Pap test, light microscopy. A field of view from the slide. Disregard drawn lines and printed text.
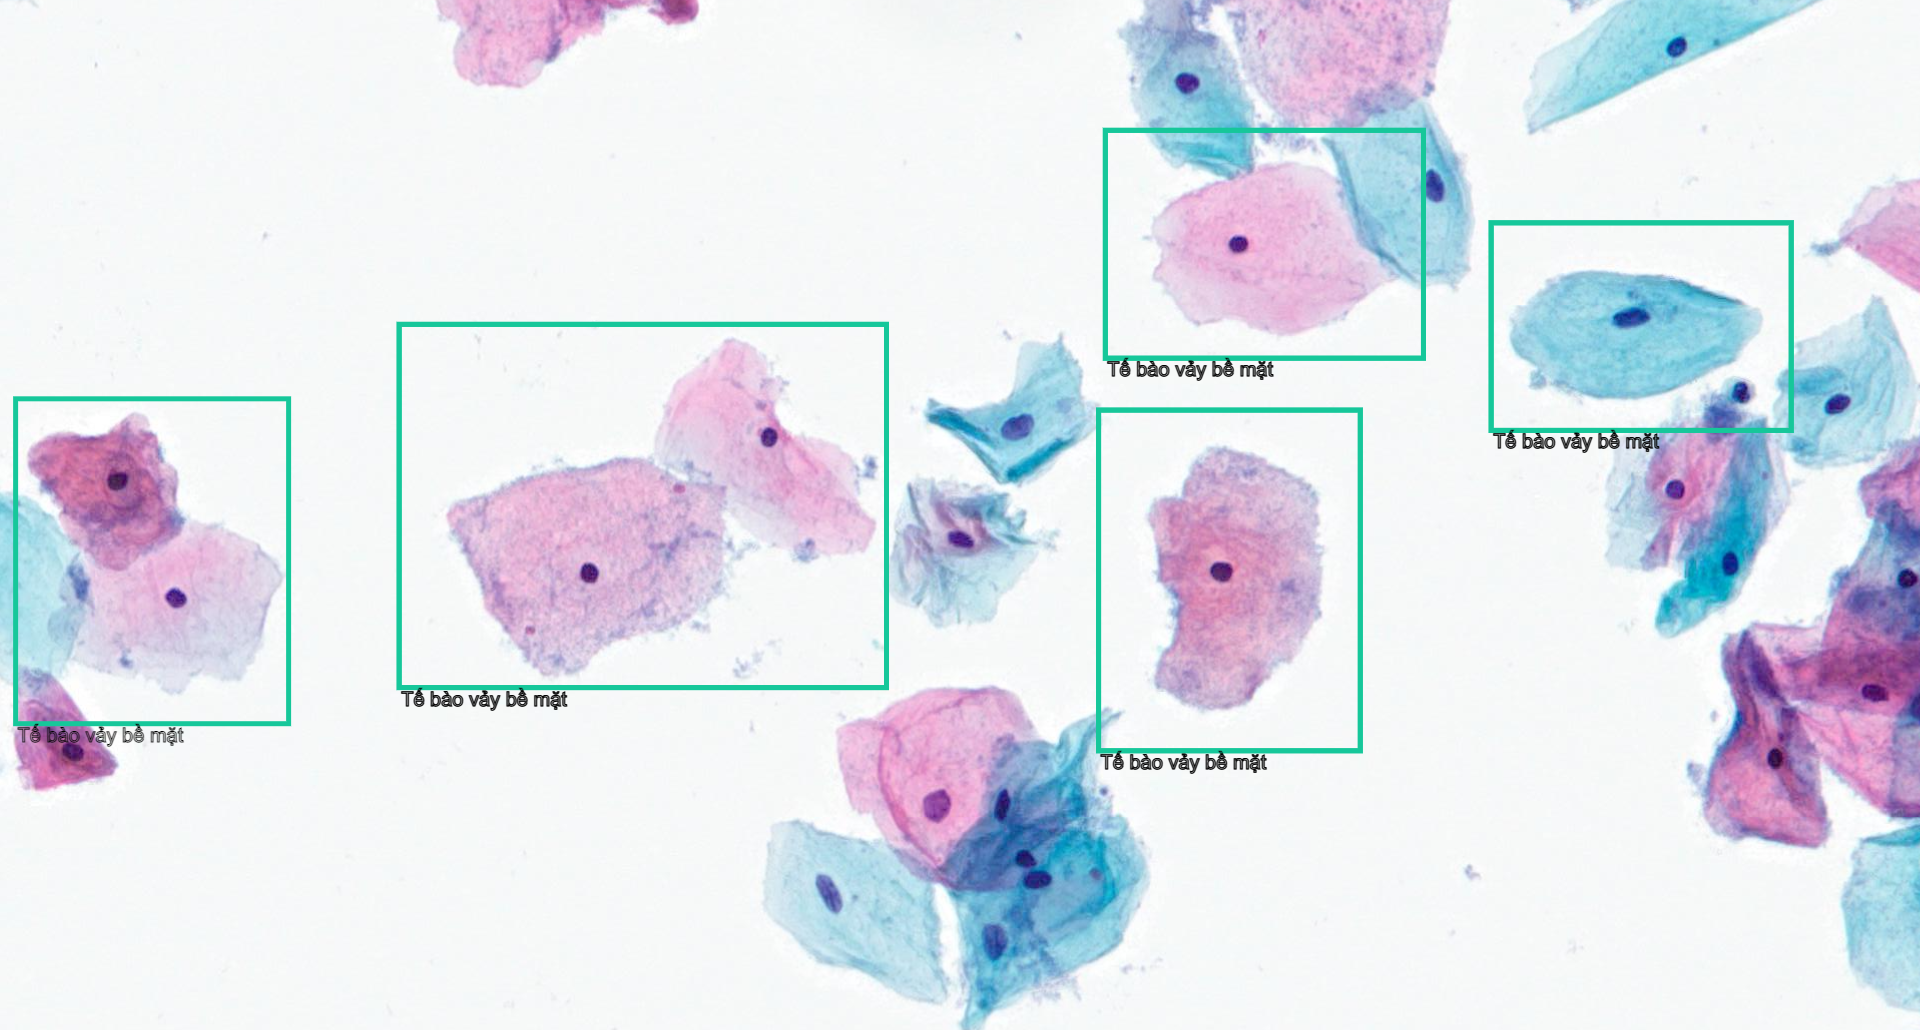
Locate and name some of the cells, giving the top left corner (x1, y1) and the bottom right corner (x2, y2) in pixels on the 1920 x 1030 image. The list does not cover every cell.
- x1=16, y1=399, x2=289, y2=724: superficial squamous cell(s)
- x1=399, y1=324, x2=886, y2=688: superficial squamous cell(s)
- x1=713, y1=679, x2=1200, y2=1028: intermediate squamous cell(s)
- x1=891, y1=304, x2=1099, y2=494: intermediate squamous cell(s)
- x1=1099, y1=410, x2=1360, y2=751: superficial squamous cell(s)
- x1=1105, y1=130, x2=1423, y2=358: superficial squamous cell(s)
- x1=1491, y1=223, x2=1791, y2=430: superficial squamous cell(s)